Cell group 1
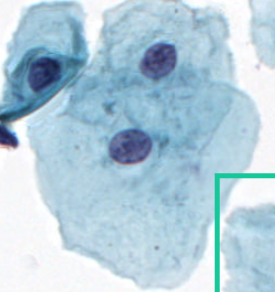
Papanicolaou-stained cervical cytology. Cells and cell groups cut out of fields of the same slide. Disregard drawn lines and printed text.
Interpretation: intermediate squamous cell(s).
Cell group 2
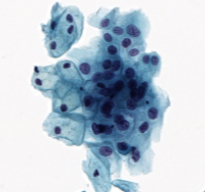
Read as low-grade squamous intraepithelial lesion (LSIL).
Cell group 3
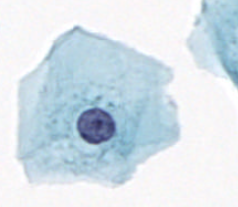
Interpretation: intermediate squamous cell(s).